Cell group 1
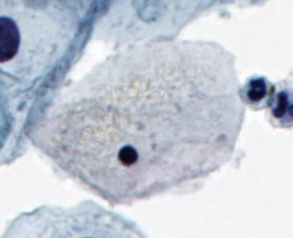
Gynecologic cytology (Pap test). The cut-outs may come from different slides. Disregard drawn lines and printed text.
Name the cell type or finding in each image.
Read as superficial squamous cell(s).
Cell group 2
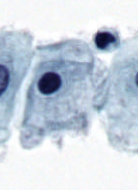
Superficial squamous cell(s).
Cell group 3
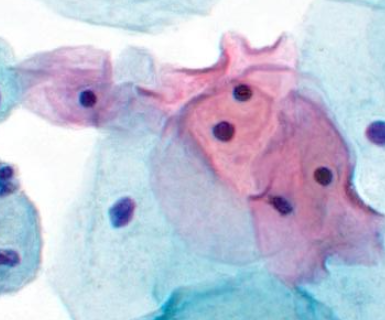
The finding here is superficial squamous cell(s).
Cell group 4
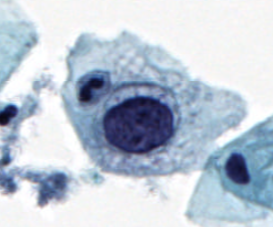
LSIL. Category: epithelial cell abnormality, squamous.
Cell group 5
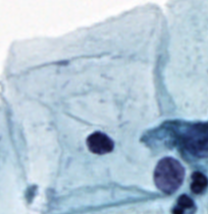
Intermediate squamous cell(s).
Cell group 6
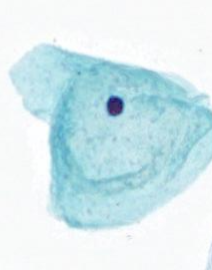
The finding here is superficial squamous cell(s).